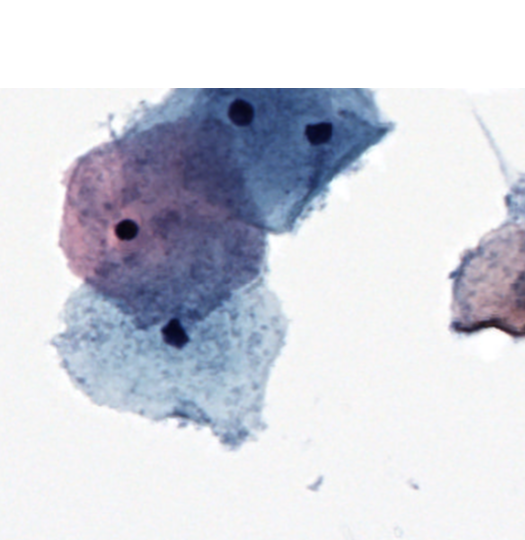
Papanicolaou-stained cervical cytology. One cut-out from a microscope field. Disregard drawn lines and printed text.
This shows shift in flora suggestive of bacterial vaginosis.